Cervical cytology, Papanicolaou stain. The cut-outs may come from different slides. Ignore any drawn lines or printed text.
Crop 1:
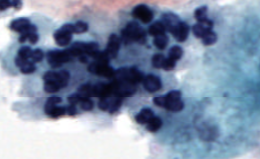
{"finding": "neutrophil(s)"}
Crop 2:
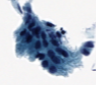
{"finding": "squamous cell(s) with repair", "category": "non-neoplastic finding"}
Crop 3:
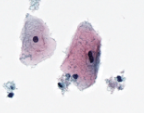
{"finding": "superficial squamous cell(s)", "category": "normal cellular component"}
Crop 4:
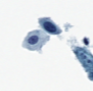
{"finding": "squamous metaplasia", "category": "non-neoplastic finding"}